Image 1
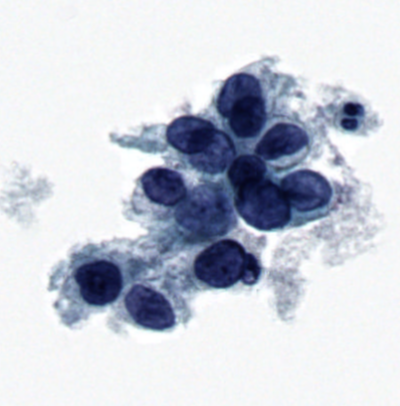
Pap test, light microscopy.
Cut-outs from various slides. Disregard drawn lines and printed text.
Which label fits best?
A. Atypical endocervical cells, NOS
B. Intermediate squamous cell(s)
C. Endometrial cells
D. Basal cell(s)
C. Endometrial cells
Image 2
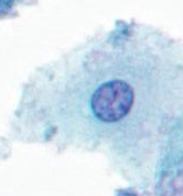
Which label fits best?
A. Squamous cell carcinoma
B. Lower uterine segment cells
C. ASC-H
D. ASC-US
D. ASC-US